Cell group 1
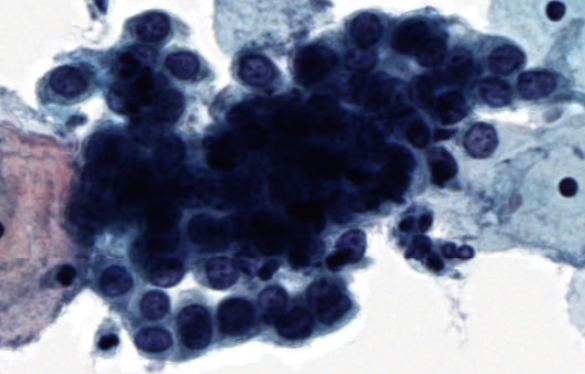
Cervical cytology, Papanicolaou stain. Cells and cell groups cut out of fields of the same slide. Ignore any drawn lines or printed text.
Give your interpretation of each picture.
Read as endometrial cells.
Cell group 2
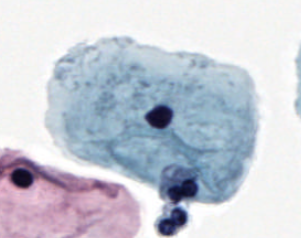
Superficial squamous cell(s). Category: normal cellular component.
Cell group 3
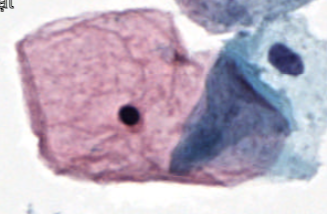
The finding here is superficial squamous cell(s).
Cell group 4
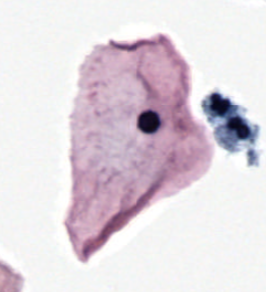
This shows superficial squamous cell(s).
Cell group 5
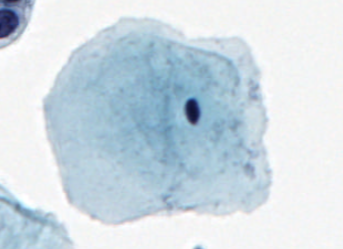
Superficial squamous cell(s).